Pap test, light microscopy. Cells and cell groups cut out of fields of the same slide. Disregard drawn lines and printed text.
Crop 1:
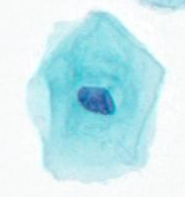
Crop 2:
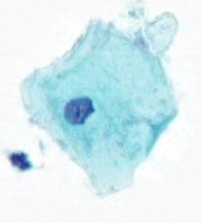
Crop 1: intermediate squamous cell(s)
Crop 2: intermediate squamous cell(s)